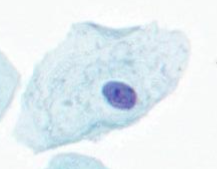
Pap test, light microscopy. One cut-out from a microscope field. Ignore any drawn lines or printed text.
This shows intermediate squamous cell(s).